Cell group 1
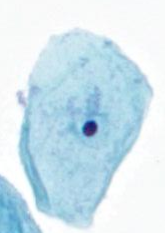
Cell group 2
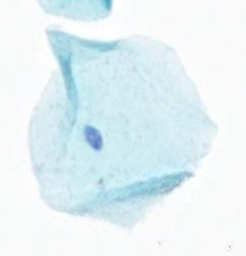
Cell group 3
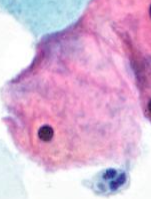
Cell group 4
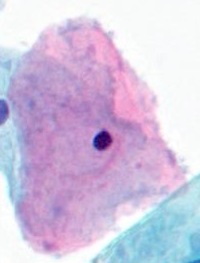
Pap test, light microscopy.
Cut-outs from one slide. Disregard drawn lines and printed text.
Cell group 1: intermediate squamous cell(s)
Cell group 2: intermediate squamous cell(s)
Cell group 3: superficial squamous cell(s)
Cell group 4: superficial squamous cell(s)